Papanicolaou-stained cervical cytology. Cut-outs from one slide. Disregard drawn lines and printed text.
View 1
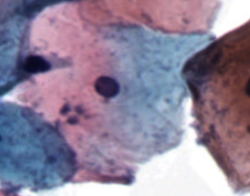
Seen here: superficial squamous cell(s) (category: normal cellular component).
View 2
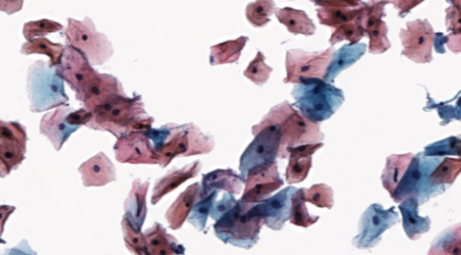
Candida spp.
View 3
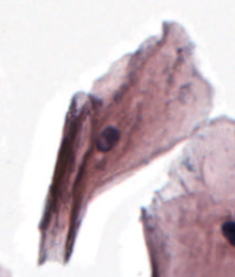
This shows superficial squamous cell(s).
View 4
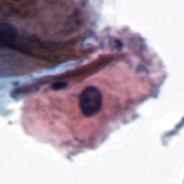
The finding here is superficial squamous cell(s).
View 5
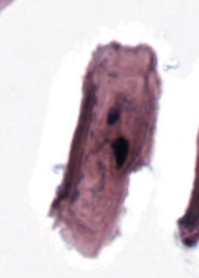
Superficial squamous cell(s).